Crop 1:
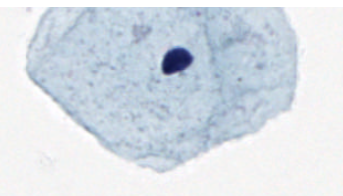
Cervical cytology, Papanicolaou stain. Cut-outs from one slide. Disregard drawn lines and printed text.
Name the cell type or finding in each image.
Read as superficial squamous cell(s).
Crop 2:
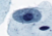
Read as parabasal cell(s).
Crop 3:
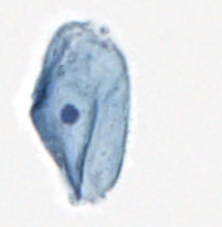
Seen here: intermediate squamous cell(s) (category: normal cellular component).
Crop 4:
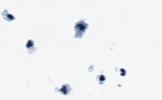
This shows polymorphonuclear neutrophil(s).
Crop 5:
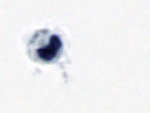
Polymorphonuclear neutrophil(s).